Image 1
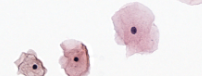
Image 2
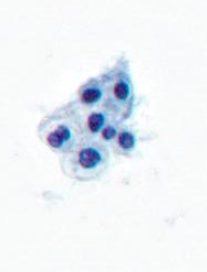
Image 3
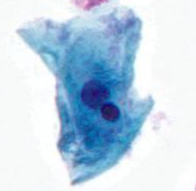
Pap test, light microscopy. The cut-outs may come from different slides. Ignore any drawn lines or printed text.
{"image_1": "superficial squamous cell(s)", "image_2": "neutrophil(s)", "image_3": "intermediate squamous cell(s)"}